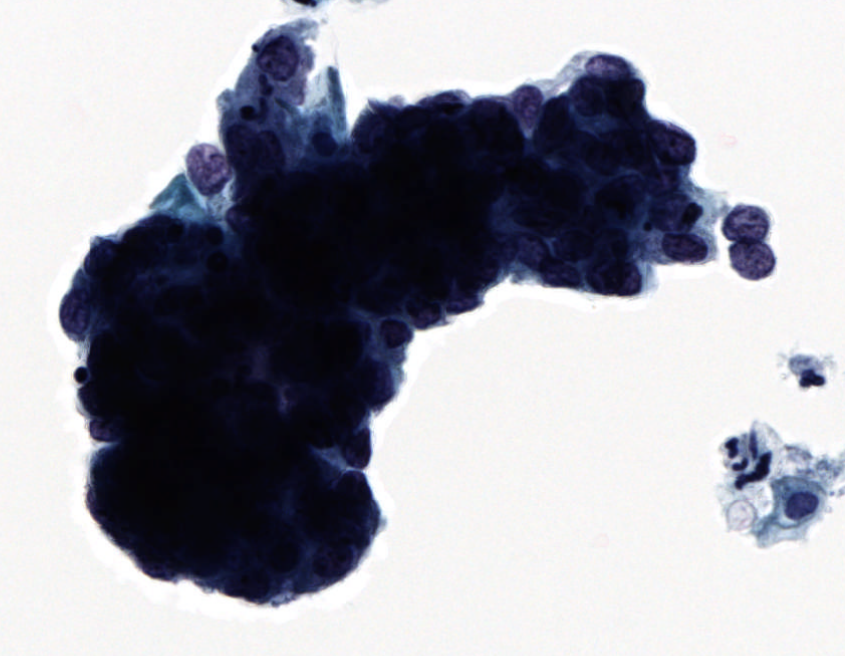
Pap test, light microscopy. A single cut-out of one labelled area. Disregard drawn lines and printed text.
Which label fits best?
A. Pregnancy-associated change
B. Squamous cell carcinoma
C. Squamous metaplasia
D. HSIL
D. HSIL